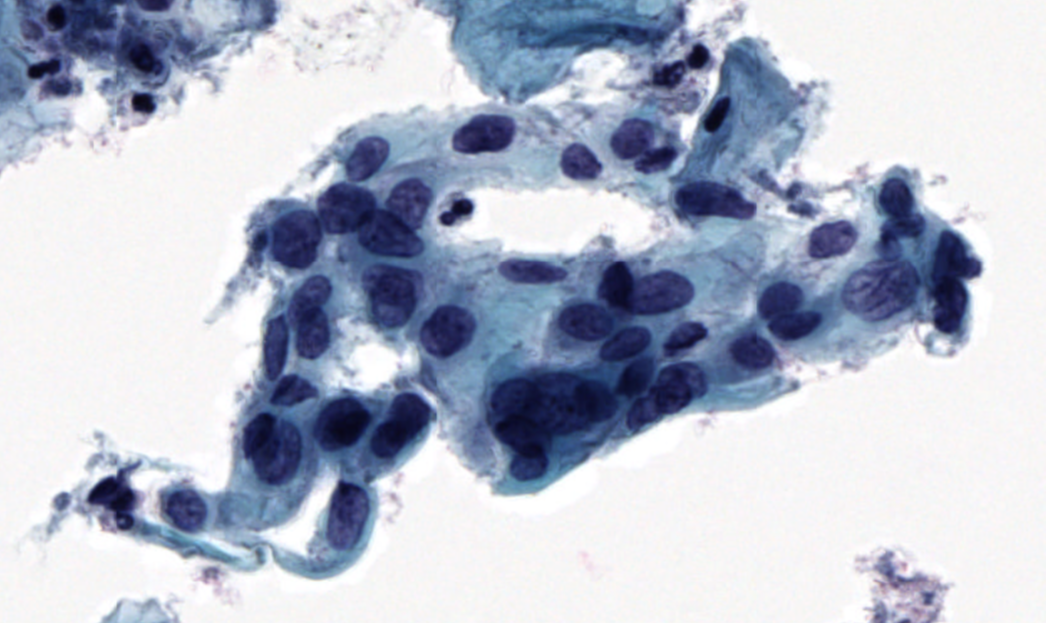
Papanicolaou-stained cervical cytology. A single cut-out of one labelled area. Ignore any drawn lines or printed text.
Interpretation: HSIL.